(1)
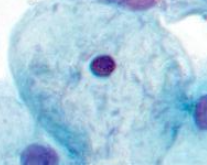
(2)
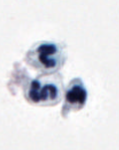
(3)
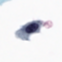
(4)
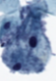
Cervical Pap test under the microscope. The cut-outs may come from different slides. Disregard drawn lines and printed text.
Image 1: superficial squamous cell(s)
Image 2: polymorphonuclear neutrophil(s)
Image 3: endocervical glandular cell(s)
Image 4: shift in flora suggestive of bacterial vaginosis